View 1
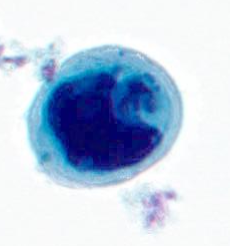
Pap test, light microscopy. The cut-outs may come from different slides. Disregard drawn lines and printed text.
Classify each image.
High-grade squamous intraepithelial lesion (HSIL). Category: epithelial cell abnormality, squamous.
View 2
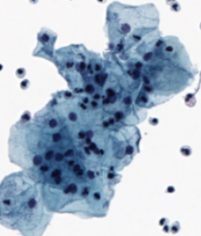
Interpretation: intermediate squamous cell(s).
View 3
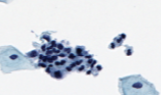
Polymorphonuclear neutrophil(s).
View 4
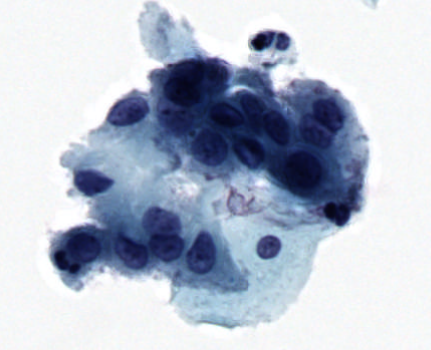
Read as high-grade squamous intraepithelial lesion (HSIL).